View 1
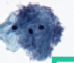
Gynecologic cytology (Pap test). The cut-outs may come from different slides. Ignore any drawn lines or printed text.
Interpretation: Gardnerella vaginalis (shift in flora suggestive of bacterial vaginosis).
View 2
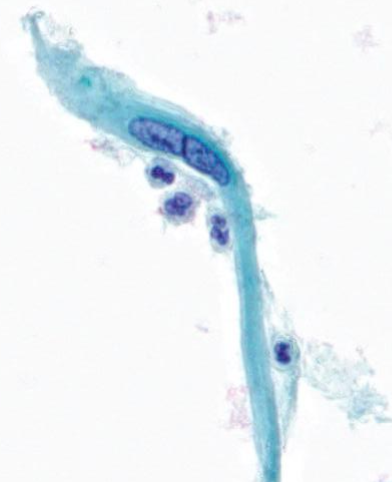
Squamous cell carcinoma. Category: epithelial cell abnormality, squamous.
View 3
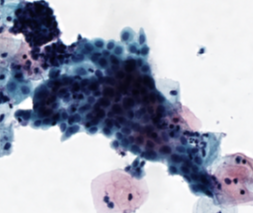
Squamous metaplasia. Category: non-neoplastic finding.
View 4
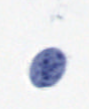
Read as lymphocyte(s).
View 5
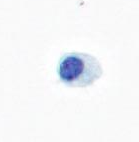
This shows lymphocyte(s).
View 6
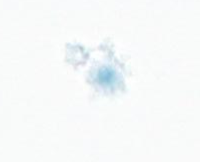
Trichomonas vaginalis. Category: organism.
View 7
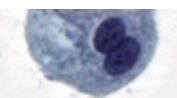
The finding here is squamous cell(s) with repair.
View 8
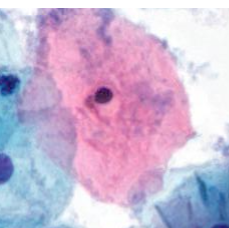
Superficial squamous cell(s). Category: normal cellular component.